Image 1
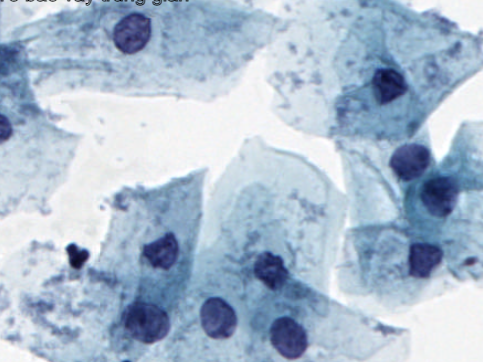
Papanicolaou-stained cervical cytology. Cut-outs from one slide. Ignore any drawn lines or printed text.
The finding here is Candida spp.
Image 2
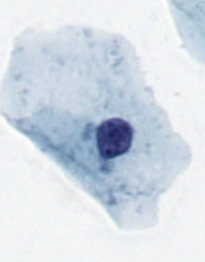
This shows intermediate squamous cell(s).
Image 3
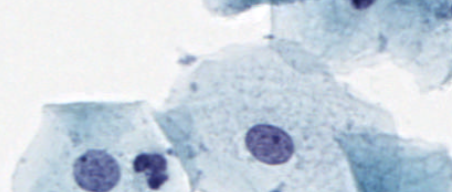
Interpretation: intermediate squamous cell(s).
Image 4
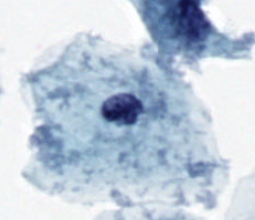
Intermediate squamous cell(s).
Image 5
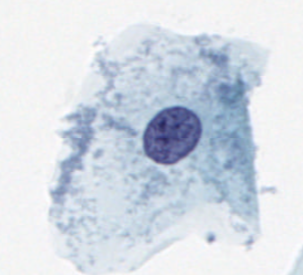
The finding here is intermediate squamous cell(s).
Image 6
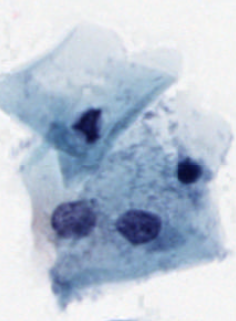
Intermediate squamous cell(s). Category: normal cellular component.